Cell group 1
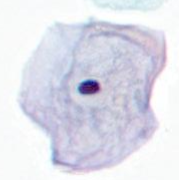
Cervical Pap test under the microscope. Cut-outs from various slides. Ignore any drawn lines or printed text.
{"finding": "superficial squamous cell(s)", "category": "normal cellular component"}
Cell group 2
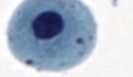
{"finding": "parabasal cell(s)", "category": "normal cellular component"}
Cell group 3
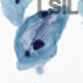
{"finding": "LSIL", "category": "epithelial cell abnormality, squamous"}
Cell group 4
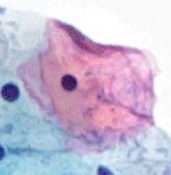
{"finding": "superficial squamous cell(s)", "category": "normal cellular component"}
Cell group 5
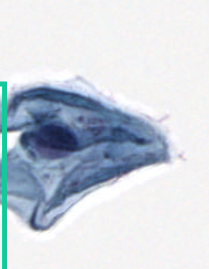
{"finding": "intermediate squamous cell(s)", "category": "normal cellular component"}